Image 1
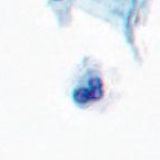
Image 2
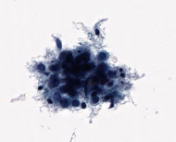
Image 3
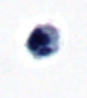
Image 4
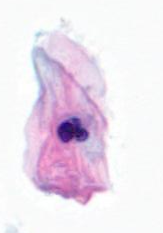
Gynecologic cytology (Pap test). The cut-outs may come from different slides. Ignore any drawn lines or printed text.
Image 1: neutrophil(s)
Image 2: parabasal cell(s)
Image 3: neutrophil(s)
Image 4: superficial squamous cell(s)